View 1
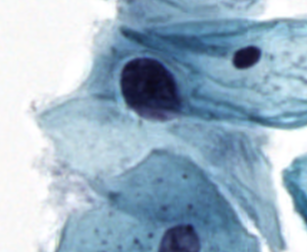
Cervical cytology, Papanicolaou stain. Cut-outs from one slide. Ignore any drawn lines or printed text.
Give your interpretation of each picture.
Interpretation: ASC-US.
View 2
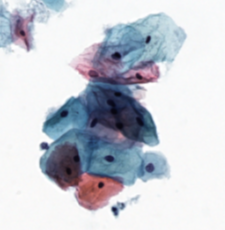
The finding here is superficial squamous cell(s).
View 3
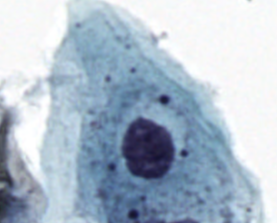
LSIL.
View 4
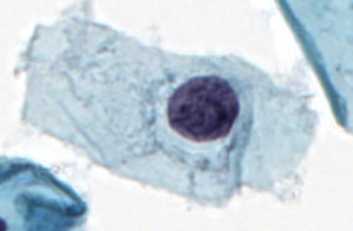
The finding here is LSIL.
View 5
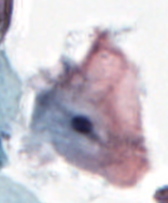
The finding here is superficial squamous cell(s).
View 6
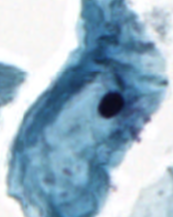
Seen here: superficial squamous cell(s) (category: normal cellular component).
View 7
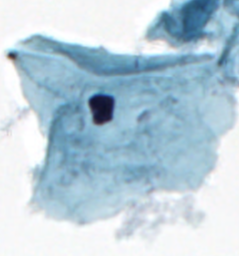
Superficial squamous cell(s). Category: normal cellular component.
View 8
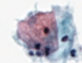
Superficial squamous cell(s). Category: normal cellular component.